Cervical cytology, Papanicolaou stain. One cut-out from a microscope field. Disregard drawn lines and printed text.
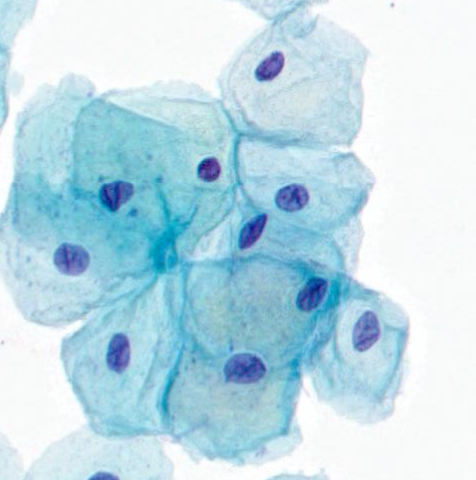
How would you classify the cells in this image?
The finding here is intermediate squamous cell(s).